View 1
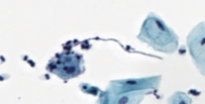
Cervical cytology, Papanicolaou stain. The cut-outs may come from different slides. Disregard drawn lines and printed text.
Read as Candida spp.
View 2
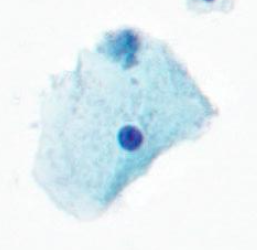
Superficial squamous cell(s).
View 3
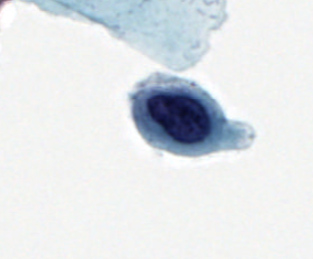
This shows ASC-H.